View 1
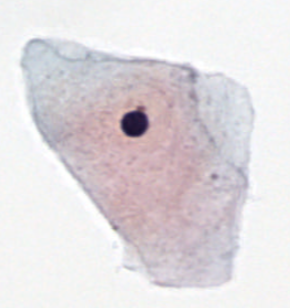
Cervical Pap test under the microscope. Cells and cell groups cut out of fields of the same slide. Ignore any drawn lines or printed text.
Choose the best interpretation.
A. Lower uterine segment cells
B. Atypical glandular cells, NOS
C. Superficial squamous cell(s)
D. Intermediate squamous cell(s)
C. Superficial squamous cell(s)
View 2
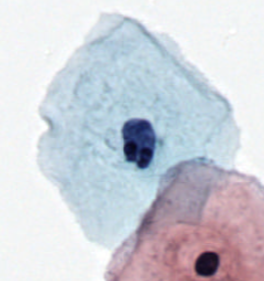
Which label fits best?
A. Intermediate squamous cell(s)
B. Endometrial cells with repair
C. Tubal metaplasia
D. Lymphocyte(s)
A. Intermediate squamous cell(s)
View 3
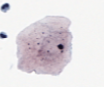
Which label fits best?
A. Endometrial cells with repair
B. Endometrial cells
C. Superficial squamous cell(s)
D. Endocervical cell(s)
C. Superficial squamous cell(s)